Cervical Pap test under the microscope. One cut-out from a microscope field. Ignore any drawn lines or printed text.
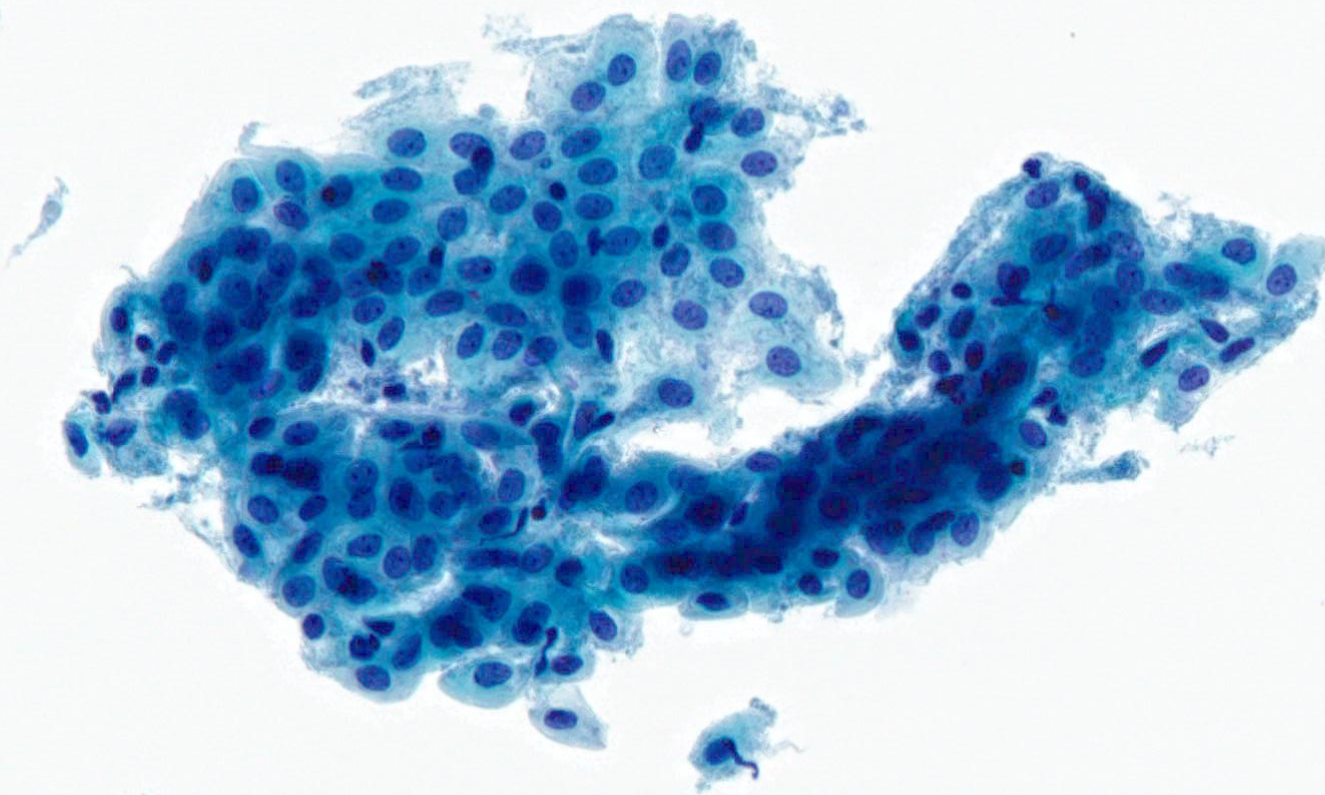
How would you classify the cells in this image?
This shows parabasal cell(s).